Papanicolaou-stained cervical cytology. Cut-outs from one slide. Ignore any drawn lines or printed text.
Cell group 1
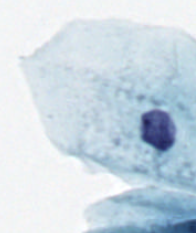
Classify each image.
This shows intermediate squamous cell(s).
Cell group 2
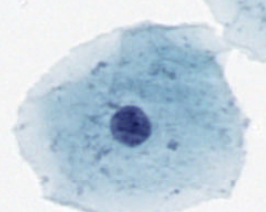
Read as intermediate squamous cell(s).
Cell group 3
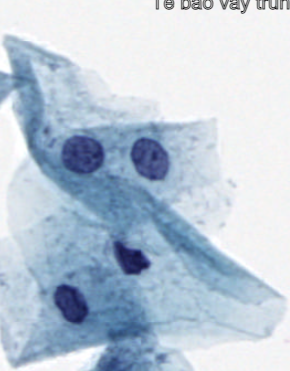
Intermediate squamous cell(s). Category: normal cellular component.
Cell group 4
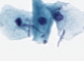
Fungal organisms morphologically consistent with Candida spp. Category: organism.
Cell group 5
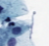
Fungal organisms morphologically consistent with Candida spp.